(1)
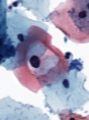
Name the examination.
Papanicolaou-stained cervical cytology.
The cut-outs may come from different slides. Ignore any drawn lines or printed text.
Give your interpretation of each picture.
Low-grade squamous intraepithelial lesion (LSIL). Category: epithelial cell abnormality, squamous.
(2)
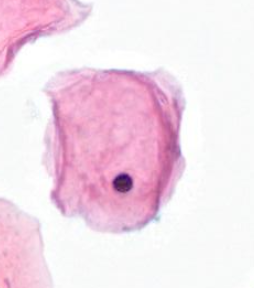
Seen here: superficial squamous cell(s) (category: normal cellular component).
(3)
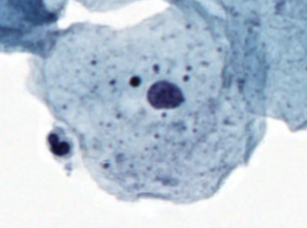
Intermediate squamous cell(s). Category: normal cellular component.